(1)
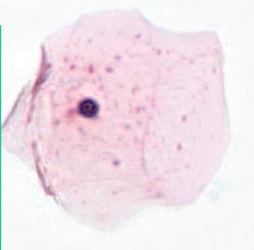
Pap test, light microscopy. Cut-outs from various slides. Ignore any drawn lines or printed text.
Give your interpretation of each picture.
Superficial squamous cell(s). Category: normal cellular component.
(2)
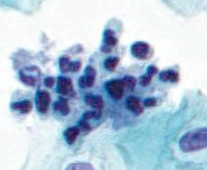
The finding here is polymorphonuclear neutrophil(s).
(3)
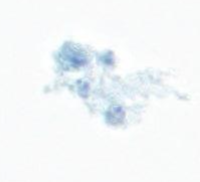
Interpretation: Trichomonas vaginalis.
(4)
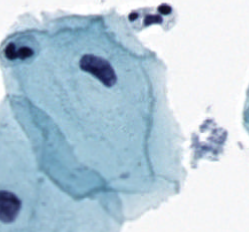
Superficial squamous cell(s).